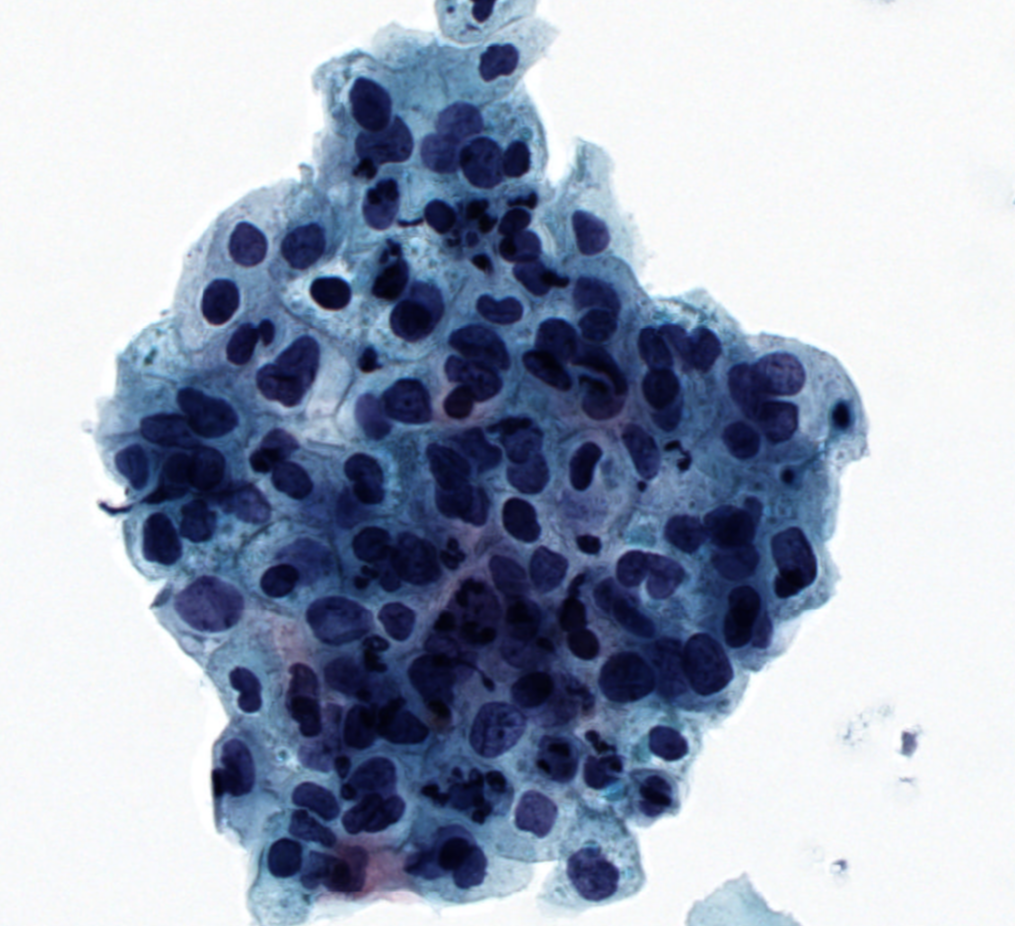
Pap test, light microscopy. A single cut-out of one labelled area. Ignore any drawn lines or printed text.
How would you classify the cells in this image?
This shows HSIL.